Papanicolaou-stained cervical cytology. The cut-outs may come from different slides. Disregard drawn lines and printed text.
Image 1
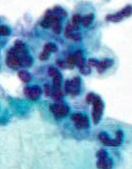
The finding here is polymorphonuclear neutrophil(s).
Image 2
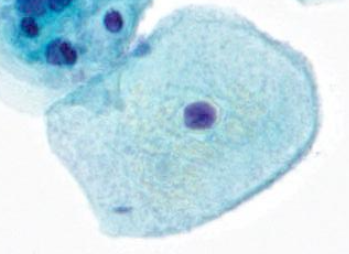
Intermediate squamous cell(s). Category: normal cellular component.
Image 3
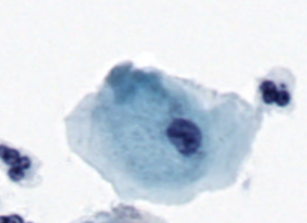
The finding here is intermediate squamous cell(s).
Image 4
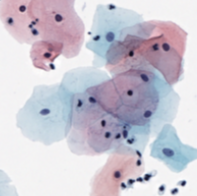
This shows superficial squamous cell(s).
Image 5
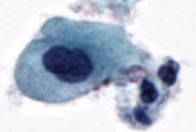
Low-grade squamous intraepithelial lesion (LSIL).
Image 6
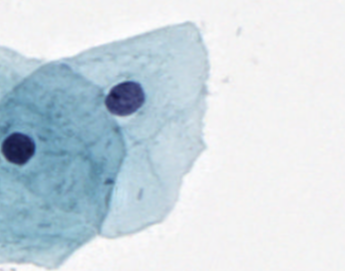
This shows intermediate squamous cell(s).
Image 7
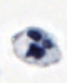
Read as polymorphonuclear neutrophil(s).
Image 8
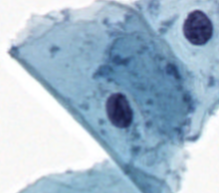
Intermediate squamous cell(s). Category: normal cellular component.